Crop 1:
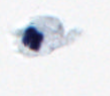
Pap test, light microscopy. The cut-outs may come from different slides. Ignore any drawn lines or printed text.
Interpretation: neutrophil(s).
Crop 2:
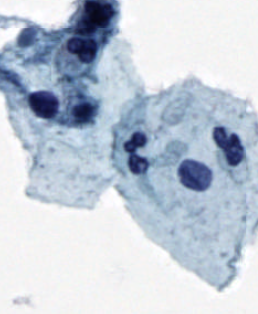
Intermediate squamous cell(s).